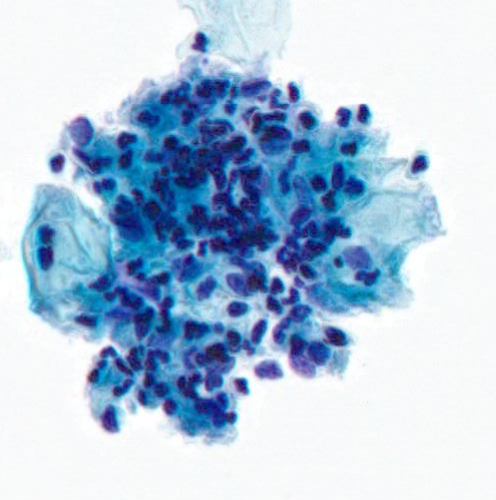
Cervical cytology, Papanicolaou stain.
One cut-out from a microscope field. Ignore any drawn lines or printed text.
Neutrophil(s).